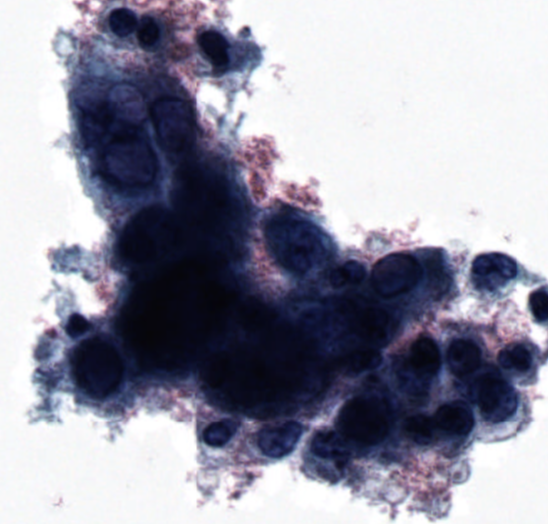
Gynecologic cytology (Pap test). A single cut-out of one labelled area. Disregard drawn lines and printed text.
Cellular changes consistent with herpes simplex virus. Category: organism.